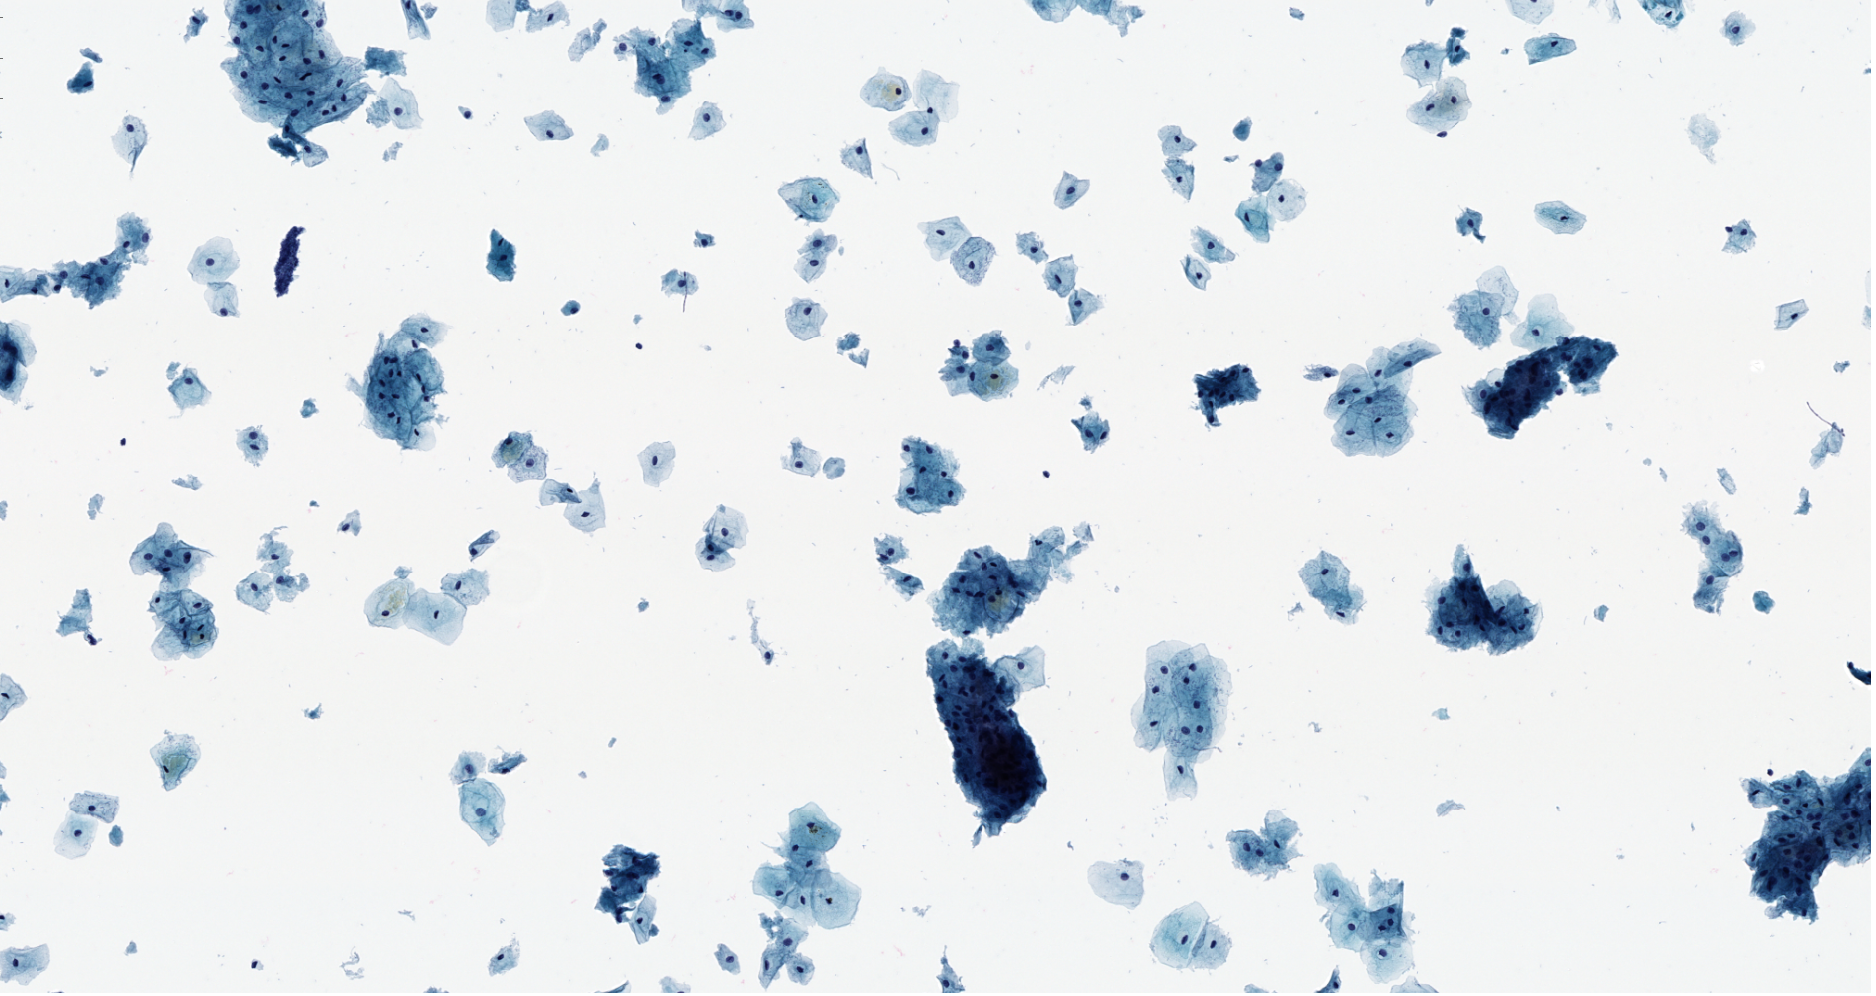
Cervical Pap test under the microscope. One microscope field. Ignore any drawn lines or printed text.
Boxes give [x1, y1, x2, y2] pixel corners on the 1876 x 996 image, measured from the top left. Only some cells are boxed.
Superficial squamous cell(s) at [346, 551, 503, 659]
Fungal organisms morphologically consistent with Candida spp. at [655, 255, 705, 328]
Fungal organisms morphologically consistent with Candida spp. at [1794, 383, 1856, 488]